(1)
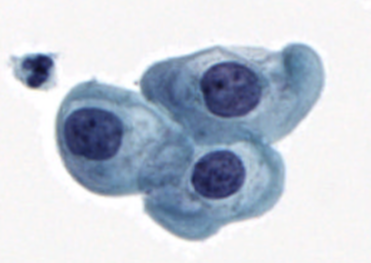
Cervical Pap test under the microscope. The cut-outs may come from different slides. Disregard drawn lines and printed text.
{"finding": "LSIL", "category": "epithelial cell abnormality, squamous"}
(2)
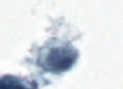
{"finding": "Trichomonas vaginalis", "category": "organism"}